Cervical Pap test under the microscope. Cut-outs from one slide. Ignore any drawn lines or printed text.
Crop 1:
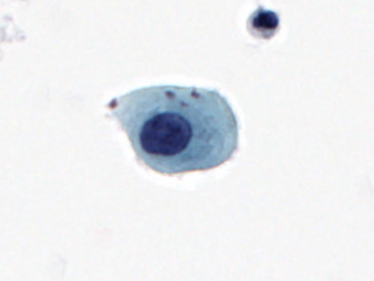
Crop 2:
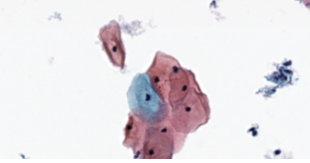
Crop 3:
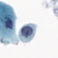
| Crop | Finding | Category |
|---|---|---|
| 1 | ASC-US | epithelial cell abnormality, squamous |
| 2 | superficial squamous cell(s) | normal cellular component |
| 3 | HSIL | epithelial cell abnormality, squamous |